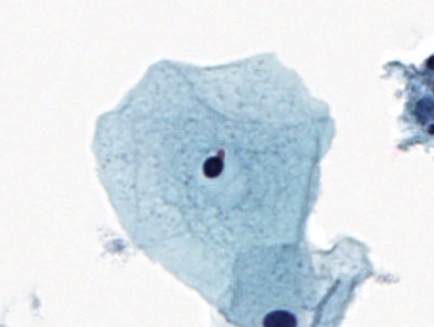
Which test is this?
Papanicolaou-stained cervical cytology.
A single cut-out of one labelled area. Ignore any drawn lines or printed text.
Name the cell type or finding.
The finding here is superficial squamous cell(s).